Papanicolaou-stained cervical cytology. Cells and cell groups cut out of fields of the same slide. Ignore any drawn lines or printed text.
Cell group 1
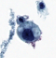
The finding here is HSIL.
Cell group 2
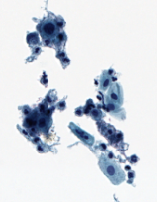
The finding here is parabasal cell(s).
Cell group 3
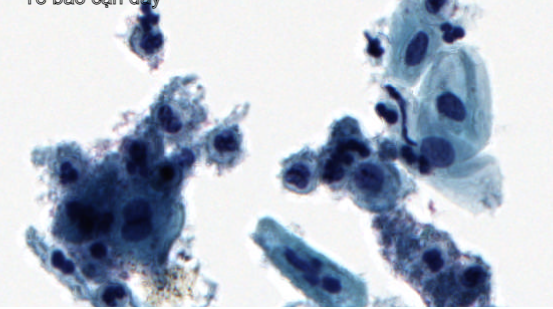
This shows parabasal cell(s).
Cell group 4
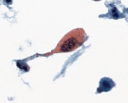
HSIL. Category: epithelial cell abnormality, squamous.
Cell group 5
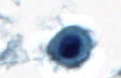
Parabasal cell(s).
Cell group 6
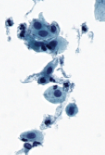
This shows parabasal cell(s).
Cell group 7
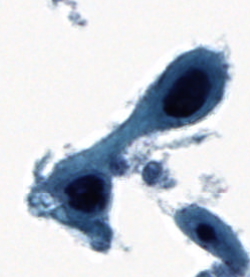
Squamous metaplasia. Category: non-neoplastic finding.
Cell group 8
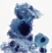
This shows HSIL.